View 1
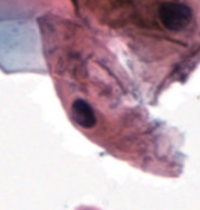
Cervical Pap test under the microscope.
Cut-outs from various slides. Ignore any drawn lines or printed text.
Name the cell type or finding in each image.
Superficial squamous cell(s).
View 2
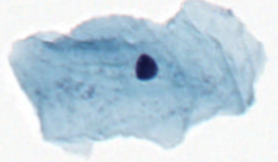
Superficial squamous cell(s).
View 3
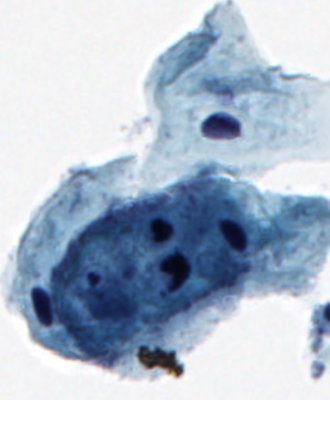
Seen here: Gardnerella vaginalis (category: organism).
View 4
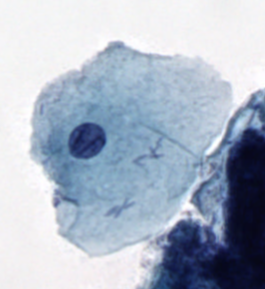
Intermediate squamous cell(s).
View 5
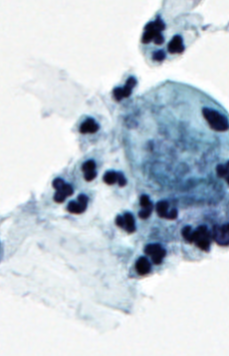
Neutrophil(s).